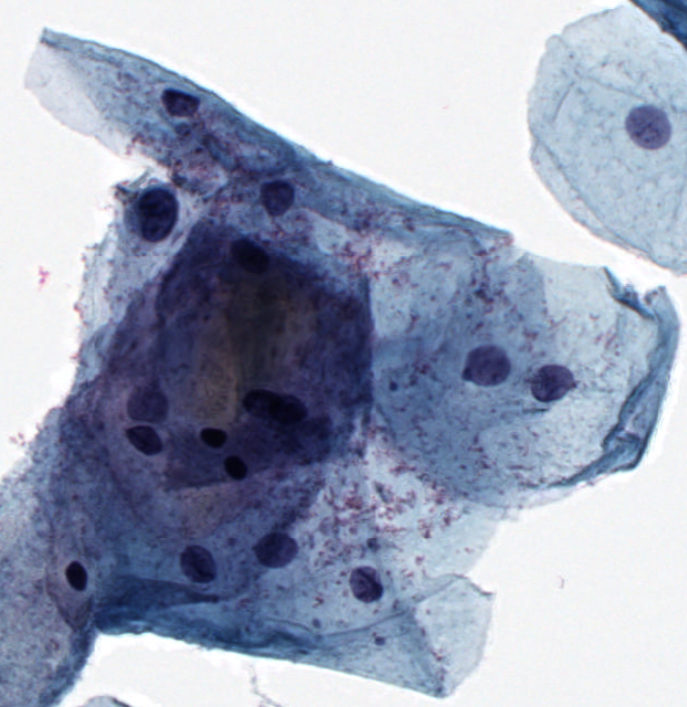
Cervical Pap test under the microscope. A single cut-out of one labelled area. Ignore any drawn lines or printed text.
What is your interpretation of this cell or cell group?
The finding here is intermediate squamous cell(s).